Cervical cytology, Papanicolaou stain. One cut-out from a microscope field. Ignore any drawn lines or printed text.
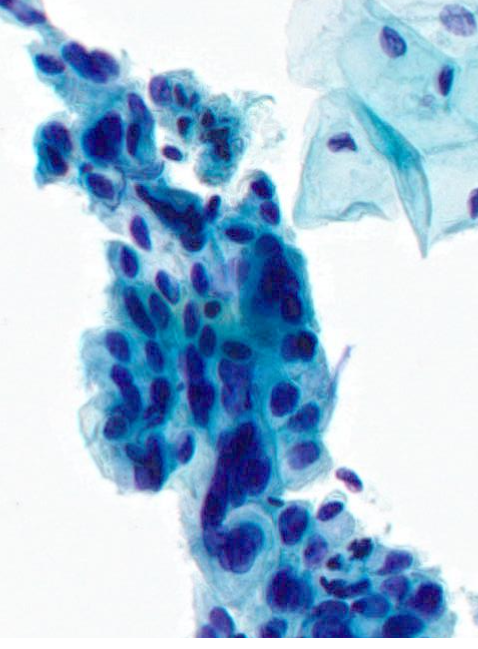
Interpretation: low-grade squamous intraepithelial lesion (LSIL).